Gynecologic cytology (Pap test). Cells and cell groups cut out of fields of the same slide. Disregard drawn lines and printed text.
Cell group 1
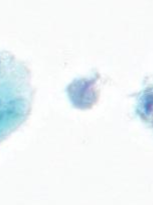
Finding: Trichomonas vaginalis
Category: organism
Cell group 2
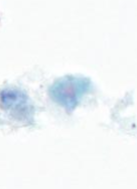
Finding: Trichomonas vaginalis
Category: organism
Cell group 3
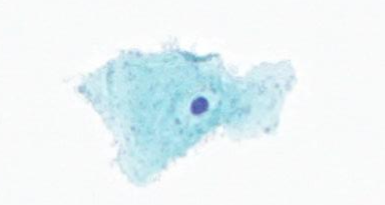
Finding: Trichomonas vaginalis
Category: organism
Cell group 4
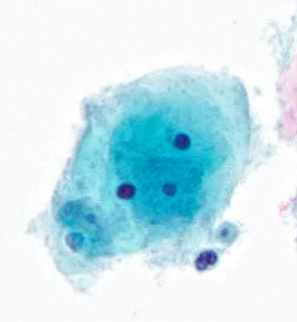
Finding: Trichomonas vaginalis
Category: organism